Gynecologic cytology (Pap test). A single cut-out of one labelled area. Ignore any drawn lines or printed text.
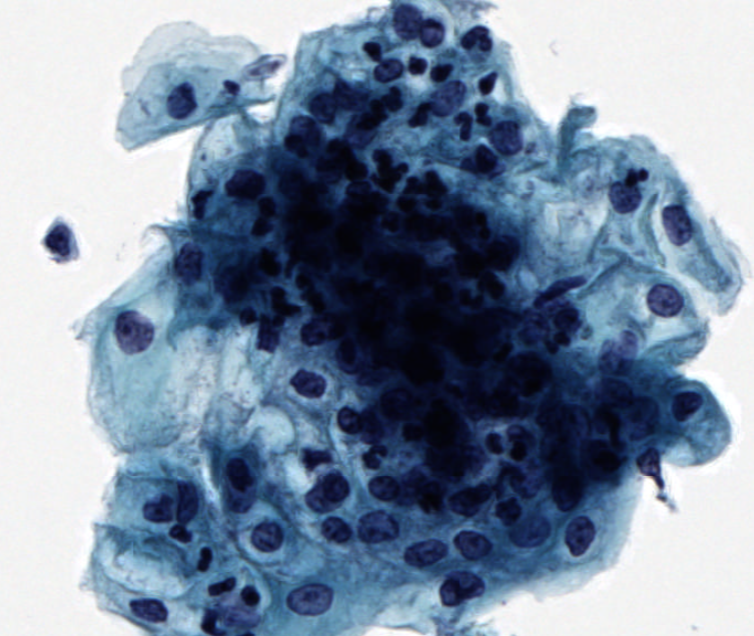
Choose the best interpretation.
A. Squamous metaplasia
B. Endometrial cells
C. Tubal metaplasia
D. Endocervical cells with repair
A. Squamous metaplasia